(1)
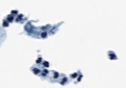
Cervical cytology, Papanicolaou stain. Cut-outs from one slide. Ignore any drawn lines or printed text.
Interpretation: polymorphonuclear neutrophil(s).
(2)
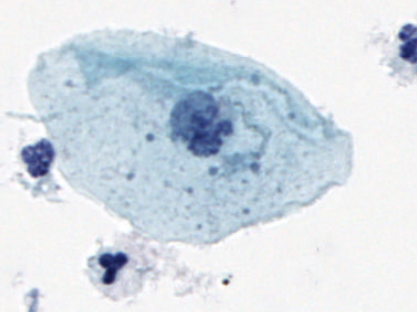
Intermediate squamous cell(s).
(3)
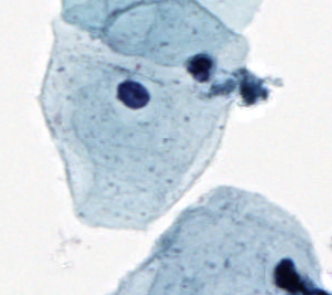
Read as superficial squamous cell(s).